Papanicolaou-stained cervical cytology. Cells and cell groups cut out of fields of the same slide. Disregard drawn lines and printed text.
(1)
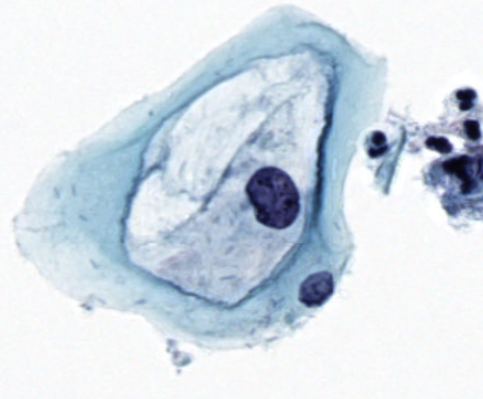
Finding: LSIL
Category: epithelial cell abnormality, squamous
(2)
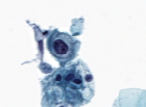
Finding: atypical squamous cells, cannot exclude HSIL (ASC-H)
Category: epithelial cell abnormality, squamous